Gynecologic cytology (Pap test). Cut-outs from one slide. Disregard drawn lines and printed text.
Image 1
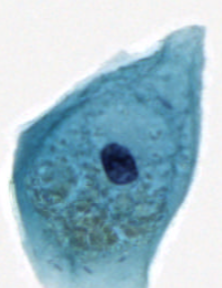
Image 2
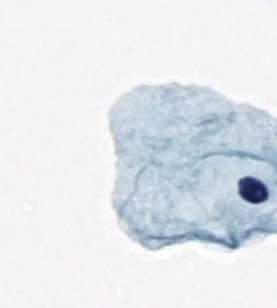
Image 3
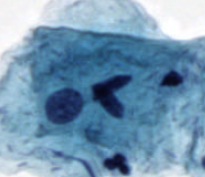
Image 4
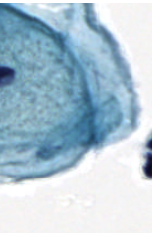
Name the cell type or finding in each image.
Image 1: intermediate squamous cell(s)
Image 2: superficial squamous cell(s)
Image 3: intermediate squamous cell(s)
Image 4: superficial squamous cell(s)